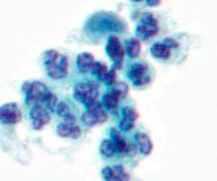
Gynecologic cytology (Pap test).
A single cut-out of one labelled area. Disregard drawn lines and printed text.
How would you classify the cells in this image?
The finding here is polymorphonuclear neutrophil(s).